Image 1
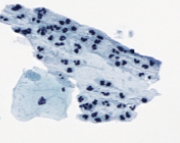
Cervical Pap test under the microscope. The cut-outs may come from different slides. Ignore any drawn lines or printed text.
The finding here is polymorphonuclear neutrophil(s).
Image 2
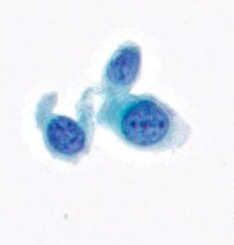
HSIL.
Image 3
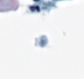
The finding here is Trichomonas vaginalis.